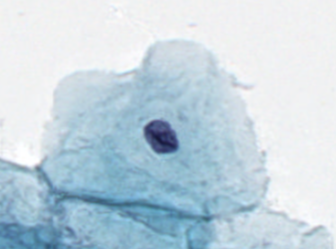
Cervical Pap test under the microscope.
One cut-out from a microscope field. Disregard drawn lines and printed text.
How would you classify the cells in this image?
Interpretation: intermediate squamous cell(s).